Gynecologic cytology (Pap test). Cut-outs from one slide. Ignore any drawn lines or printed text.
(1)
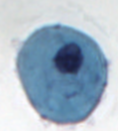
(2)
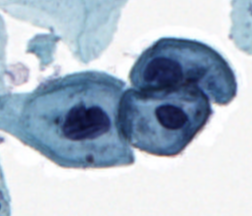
Image 1: parabasal cell(s)
Image 2: pregnancy-associated change